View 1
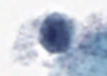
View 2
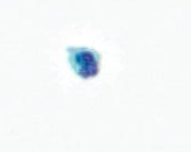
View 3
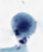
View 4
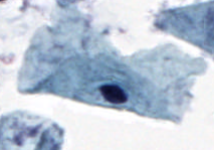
Gynecologic cytology (Pap test).
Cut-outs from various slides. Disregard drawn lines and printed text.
View 1: Trichomonas vaginalis
View 2: neutrophil(s)
View 3: atypical squamous cells of undetermined significance (ASC-US)
View 4: intermediate squamous cell(s)